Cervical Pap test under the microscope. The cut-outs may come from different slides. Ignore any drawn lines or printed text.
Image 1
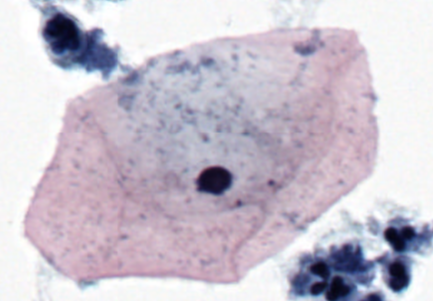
Finding: superficial squamous cell(s)
Category: normal cellular component
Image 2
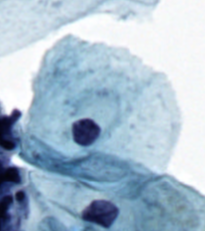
Finding: intermediate squamous cell(s)
Category: normal cellular component
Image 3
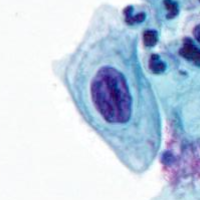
Finding: LSIL
Category: epithelial cell abnormality, squamous
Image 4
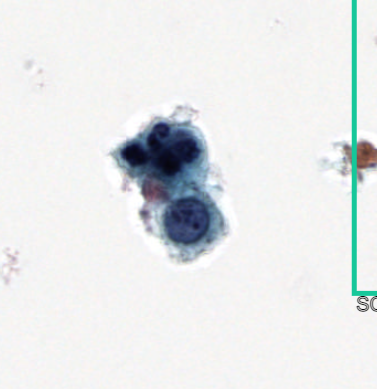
Finding: high-grade squamous intraepithelial lesion (HSIL)
Category: epithelial cell abnormality, squamous
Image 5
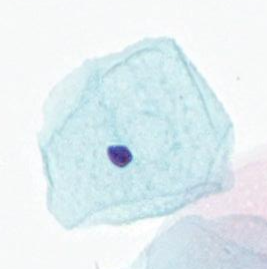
Finding: intermediate squamous cell(s)
Category: normal cellular component